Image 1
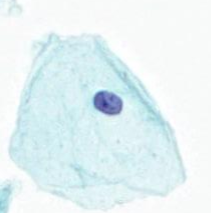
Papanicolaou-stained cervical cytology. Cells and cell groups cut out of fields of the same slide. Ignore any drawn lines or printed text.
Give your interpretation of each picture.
The finding here is intermediate squamous cell(s).
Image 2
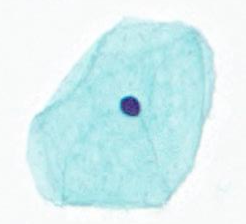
Superficial squamous cell(s).
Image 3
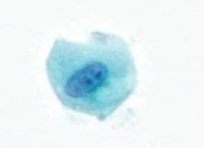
This shows squamous metaplasia.